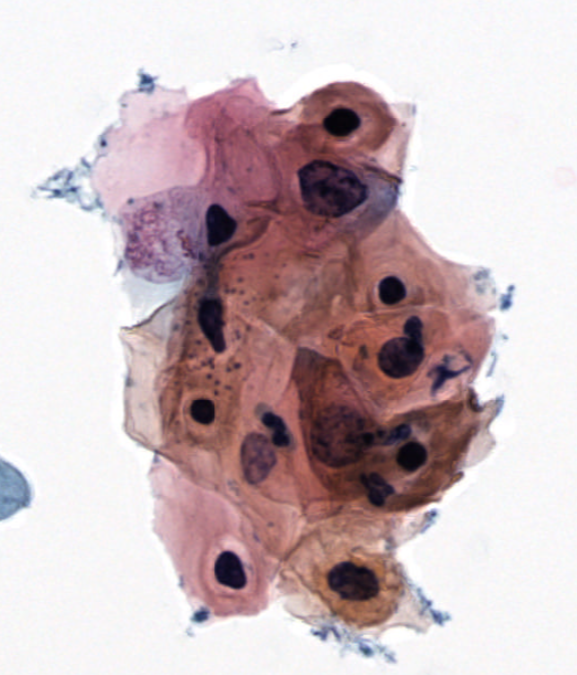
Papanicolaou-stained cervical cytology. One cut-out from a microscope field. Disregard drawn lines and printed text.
Finding: LSIL
Category: epithelial cell abnormality, squamous